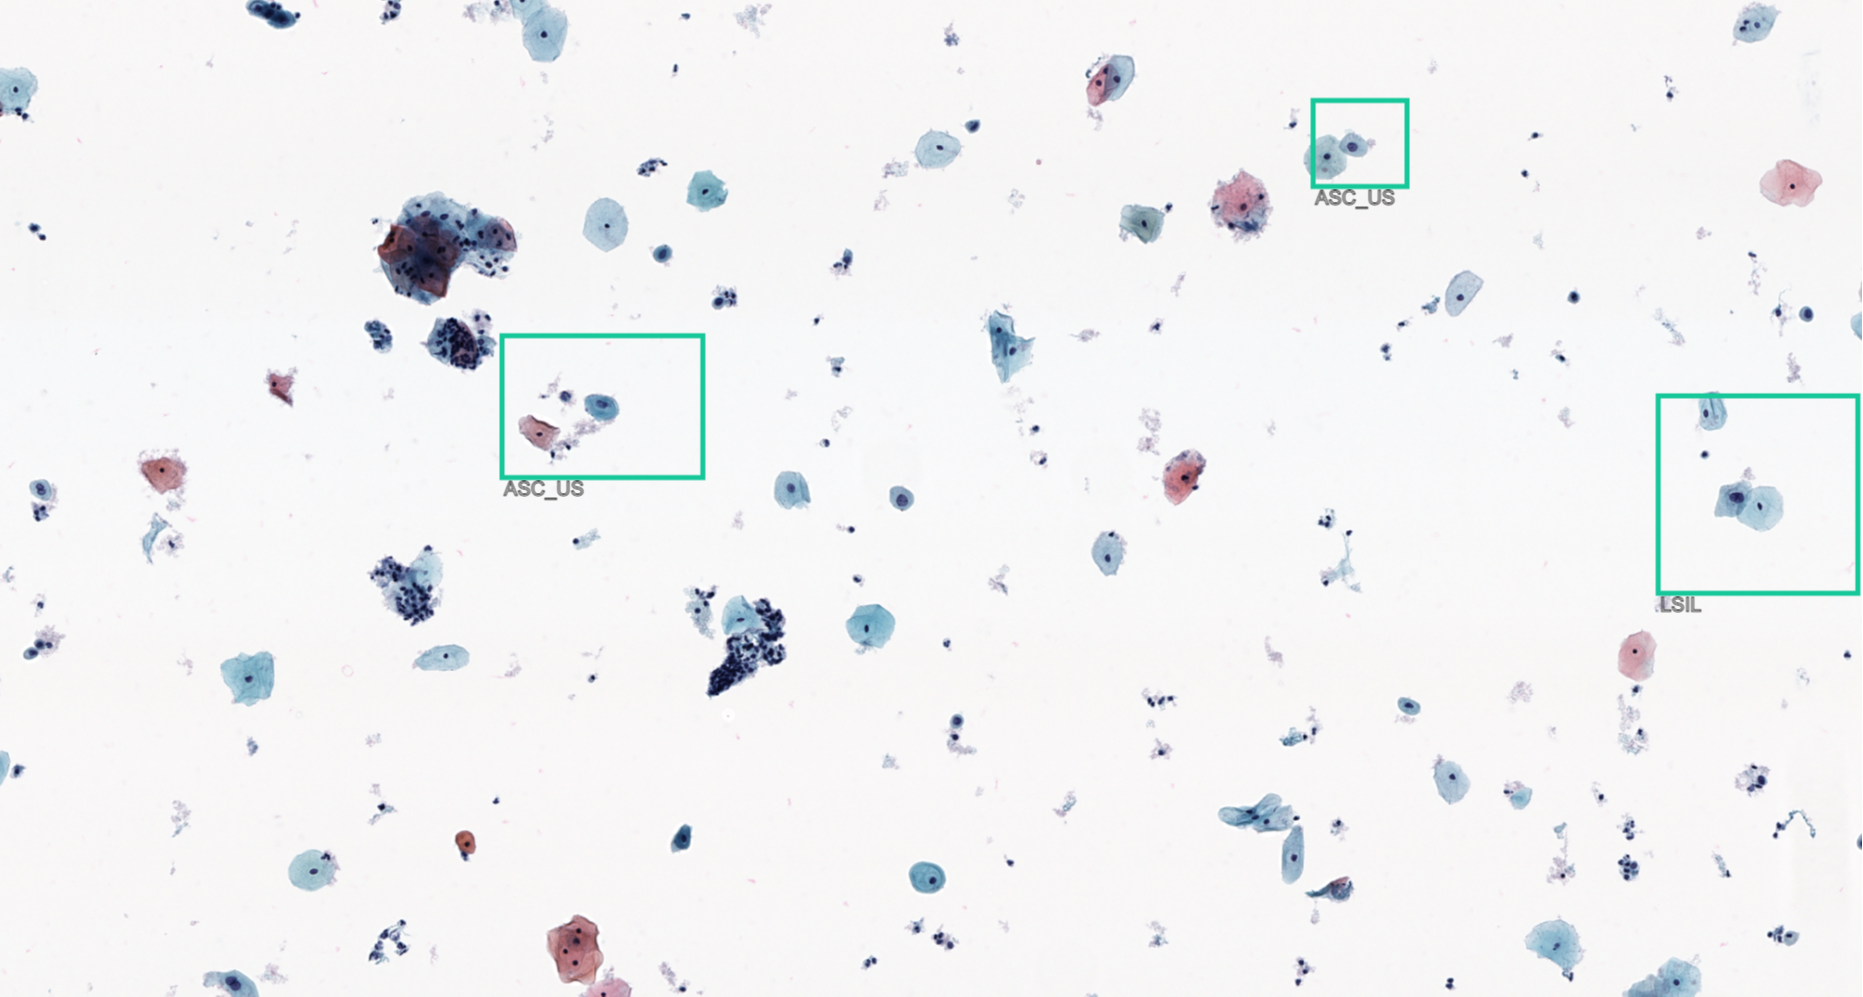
Gynecologic cytology (Pap test).
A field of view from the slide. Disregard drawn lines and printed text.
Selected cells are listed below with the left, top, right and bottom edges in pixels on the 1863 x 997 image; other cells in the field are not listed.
1. Keratotic change: left=461, top=883, right=699, bottom=997
2. Intermediate squamous cell(s): left=503, top=336, right=703, bottom=478
3. Intermediate squamous cell(s): left=1156, top=740, right=1407, bottom=898
4. Atypical squamous cells of undetermined significance (ASC-US): left=1314, top=101, right=1408, bottom=187
5. LSIL: left=1659, top=396, right=1858, bottom=594